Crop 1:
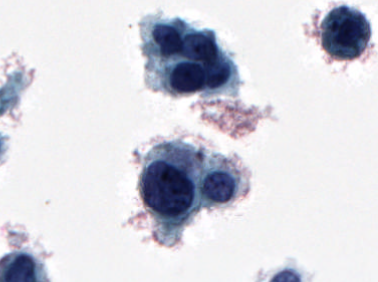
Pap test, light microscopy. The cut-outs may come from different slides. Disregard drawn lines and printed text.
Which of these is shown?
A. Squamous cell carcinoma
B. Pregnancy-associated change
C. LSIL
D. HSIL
D. HSIL
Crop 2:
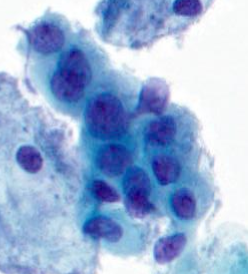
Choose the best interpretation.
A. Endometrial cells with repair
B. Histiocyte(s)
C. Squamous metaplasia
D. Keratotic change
C. Squamous metaplasia
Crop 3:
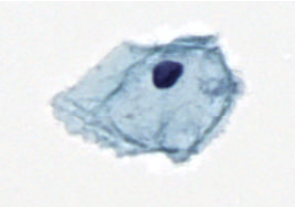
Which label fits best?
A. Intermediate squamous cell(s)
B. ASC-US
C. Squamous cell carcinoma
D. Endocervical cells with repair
A. Intermediate squamous cell(s)